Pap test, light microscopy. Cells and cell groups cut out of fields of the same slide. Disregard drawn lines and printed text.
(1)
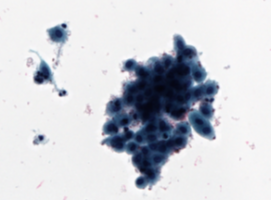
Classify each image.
Seen here: parabasal cell(s) (category: normal cellular component).
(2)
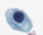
Seen here: parabasal cell(s) (category: normal cellular component).
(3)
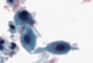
The finding here is squamous metaplasia.
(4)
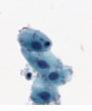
Interpretation: parabasal cell(s).